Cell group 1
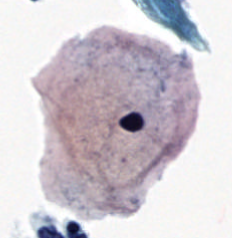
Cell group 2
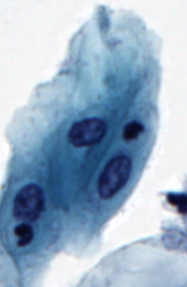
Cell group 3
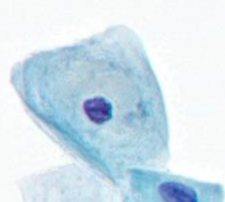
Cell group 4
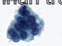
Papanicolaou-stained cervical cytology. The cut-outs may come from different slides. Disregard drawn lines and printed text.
Cell group 1: superficial squamous cell(s)
Cell group 2: intermediate squamous cell(s)
Cell group 3: intermediate squamous cell(s)
Cell group 4: endocervical glandular cell(s)